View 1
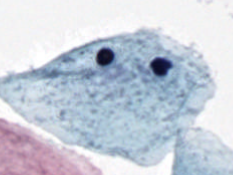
Papanicolaou-stained cervical cytology.
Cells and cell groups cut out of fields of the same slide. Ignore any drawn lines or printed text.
Superficial squamous cell(s).
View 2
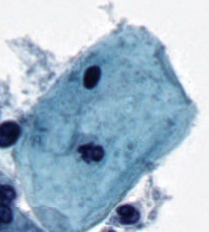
Interpretation: superficial squamous cell(s).
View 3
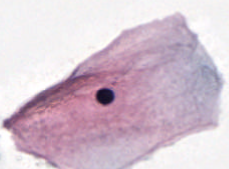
This shows superficial squamous cell(s).
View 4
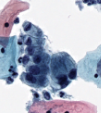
Endocervical cell(s). Category: normal cellular component.